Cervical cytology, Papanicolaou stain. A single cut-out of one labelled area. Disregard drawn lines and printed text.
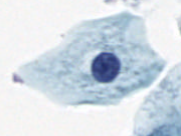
This shows intermediate squamous cell(s).